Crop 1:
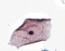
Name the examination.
Cervical cytology, Papanicolaou stain.
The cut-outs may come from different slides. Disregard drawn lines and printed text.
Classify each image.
Interpretation: superficial squamous cell(s).
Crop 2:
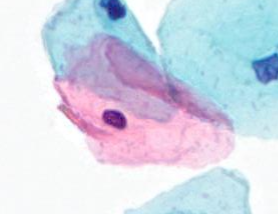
Superficial squamous cell(s). Category: normal cellular component.
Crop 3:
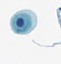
This shows parabasal cell(s).
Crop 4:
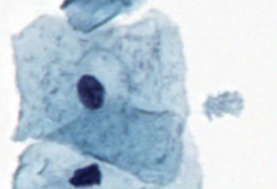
This shows intermediate squamous cell(s).